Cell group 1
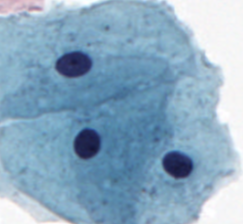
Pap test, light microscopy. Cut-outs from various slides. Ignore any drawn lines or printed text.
This shows superficial squamous cell(s).
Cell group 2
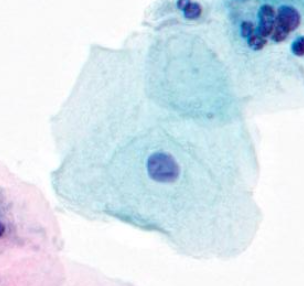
Intermediate squamous cell(s). Category: normal cellular component.